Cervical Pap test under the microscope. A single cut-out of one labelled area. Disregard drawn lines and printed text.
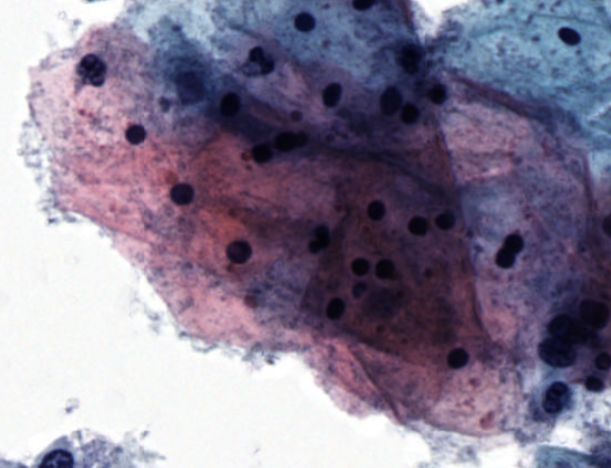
Finding: superficial squamous cell(s)
Category: normal cellular component